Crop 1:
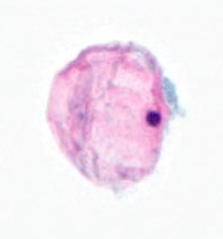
Cervical Pap test under the microscope.
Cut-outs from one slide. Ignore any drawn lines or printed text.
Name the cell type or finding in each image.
Read as superficial squamous cell(s).
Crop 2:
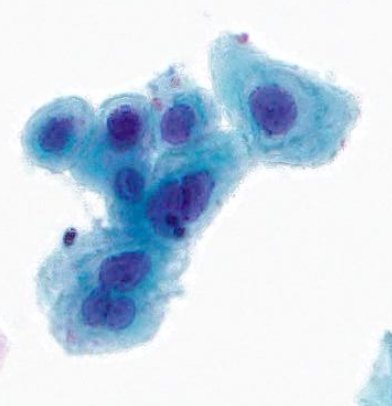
Atypical squamous cells, cannot exclude HSIL (ASC-H).
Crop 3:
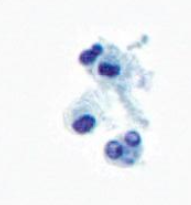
Interpretation: neutrophil(s).